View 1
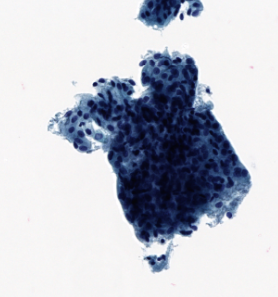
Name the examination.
Gynecologic cytology (Pap test).
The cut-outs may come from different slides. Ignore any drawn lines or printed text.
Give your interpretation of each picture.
The finding here is parabasal cell(s).
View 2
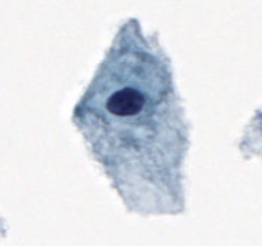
Intermediate squamous cell(s).
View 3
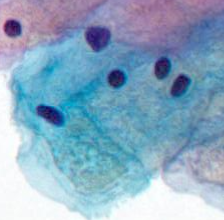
This shows superficial squamous cell(s).